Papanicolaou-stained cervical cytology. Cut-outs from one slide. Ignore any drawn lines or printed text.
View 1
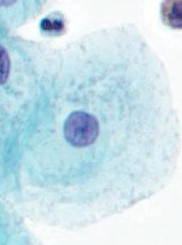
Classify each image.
Read as intermediate squamous cell(s).
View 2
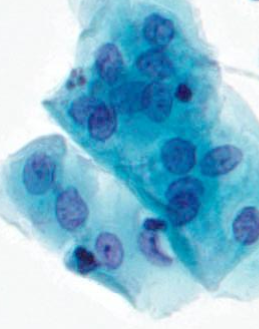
Seen here: intermediate squamous cell(s) (category: normal cellular component).
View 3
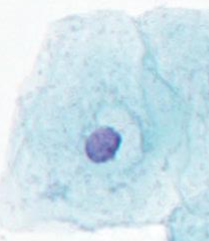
Read as intermediate squamous cell(s).
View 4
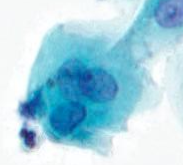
Squamous metaplasia. Category: non-neoplastic finding.